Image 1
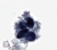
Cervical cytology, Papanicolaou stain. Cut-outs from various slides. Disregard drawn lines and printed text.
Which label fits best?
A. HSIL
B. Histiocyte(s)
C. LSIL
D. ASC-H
A. HSIL
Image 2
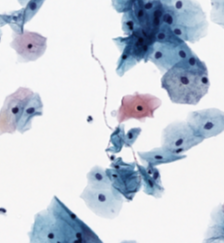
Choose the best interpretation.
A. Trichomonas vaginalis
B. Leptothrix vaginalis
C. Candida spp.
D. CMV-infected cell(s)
C. Candida spp.